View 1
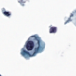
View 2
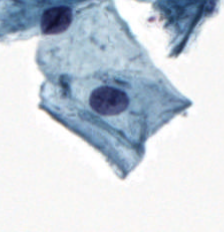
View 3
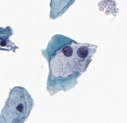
Cervical cytology, Papanicolaou stain.
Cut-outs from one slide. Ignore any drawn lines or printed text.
{"view_1": "LSIL", "view_2": "intermediate squamous cell(s)", "view_3": "LSIL"}